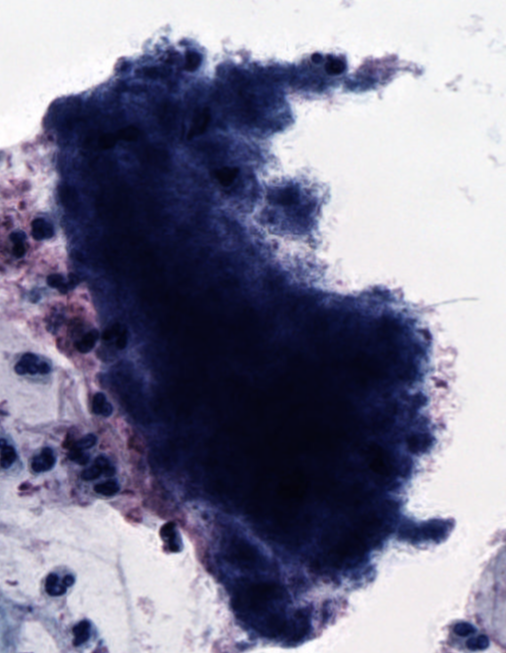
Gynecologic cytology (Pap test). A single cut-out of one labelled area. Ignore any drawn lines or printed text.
Actinomyces spp. Category: organism.